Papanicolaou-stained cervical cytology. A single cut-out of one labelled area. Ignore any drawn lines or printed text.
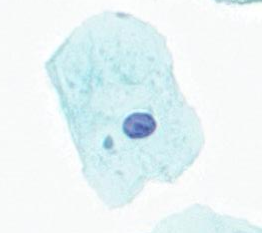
Intermediate squamous cell(s). Category: normal cellular component.